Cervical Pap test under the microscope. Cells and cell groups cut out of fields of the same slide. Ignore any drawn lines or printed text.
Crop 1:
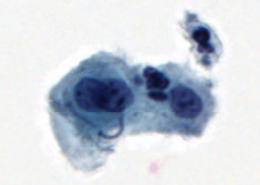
ASC-US. Category: epithelial cell abnormality, squamous.
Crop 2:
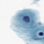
Read as squamous metaplasia.
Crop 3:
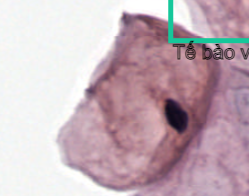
Interpretation: superficial squamous cell(s).
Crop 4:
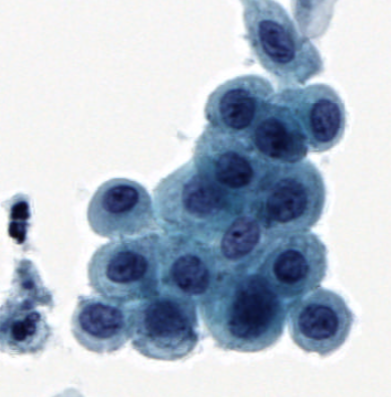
Interpretation: squamous metaplasia.
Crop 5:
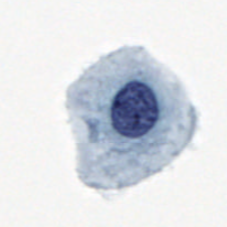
Squamous metaplasia.
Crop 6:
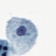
Squamous metaplasia.
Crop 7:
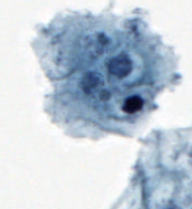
The finding here is intermediate squamous cell(s).
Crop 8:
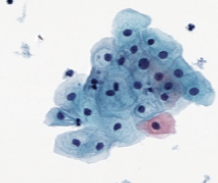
The finding here is intermediate squamous cell(s).